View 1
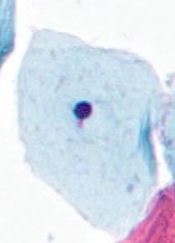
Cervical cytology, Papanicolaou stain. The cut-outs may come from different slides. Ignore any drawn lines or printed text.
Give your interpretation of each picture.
This shows superficial squamous cell(s).
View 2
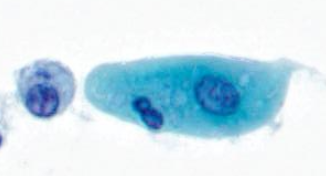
This shows squamous metaplasia.
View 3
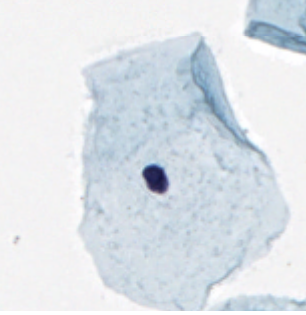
Superficial squamous cell(s). Category: normal cellular component.
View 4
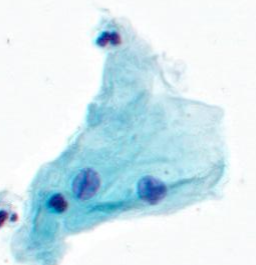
This shows intermediate squamous cell(s).
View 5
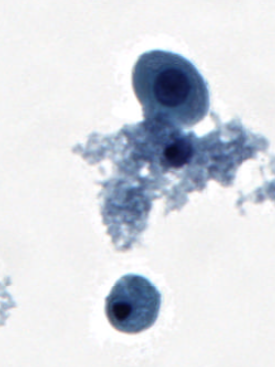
This shows parabasal cell(s).
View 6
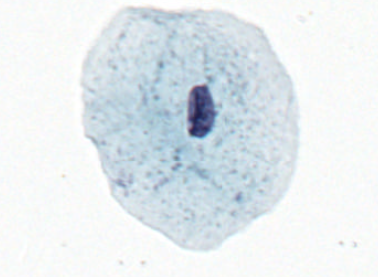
Read as intermediate squamous cell(s).
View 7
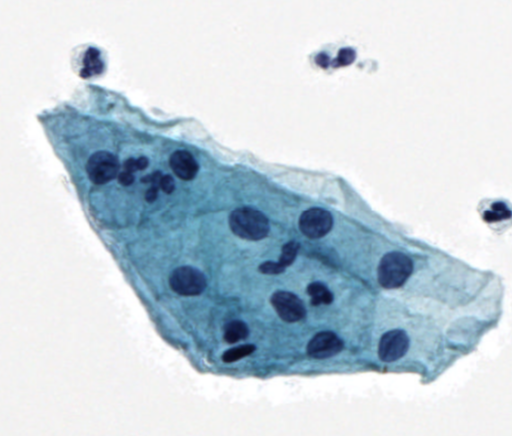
Read as intermediate squamous cell(s).
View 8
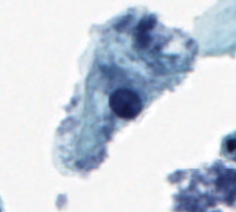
Seen here: Gardnerella vaginalis (shift in flora suggestive of bacterial vaginosis) (category: organism).